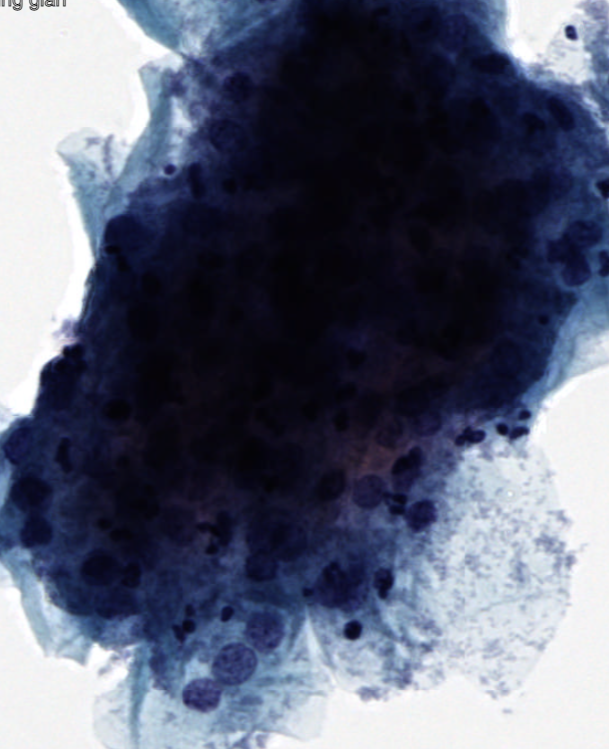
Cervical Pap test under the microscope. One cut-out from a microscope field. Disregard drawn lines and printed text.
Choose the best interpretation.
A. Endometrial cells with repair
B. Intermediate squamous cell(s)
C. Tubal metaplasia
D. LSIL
B. Intermediate squamous cell(s)